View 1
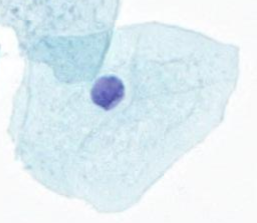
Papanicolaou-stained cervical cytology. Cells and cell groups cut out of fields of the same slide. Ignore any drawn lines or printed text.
Seen here: intermediate squamous cell(s) (category: normal cellular component).
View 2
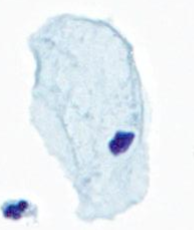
Superficial squamous cell(s). Category: normal cellular component.
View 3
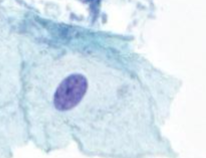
Interpretation: intermediate squamous cell(s).
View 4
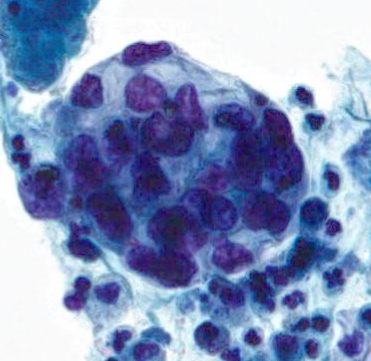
Seen here: high-grade squamous intraepithelial lesion (HSIL) (category: epithelial cell abnormality, squamous).
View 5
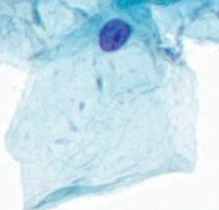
Seen here: intermediate squamous cell(s) (category: normal cellular component).